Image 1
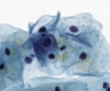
Papanicolaou-stained cervical cytology.
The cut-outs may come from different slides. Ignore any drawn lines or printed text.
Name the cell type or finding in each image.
Read as ASC-US.
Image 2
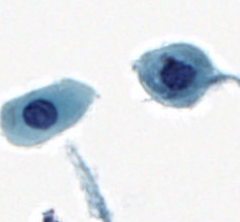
This shows squamous metaplasia.
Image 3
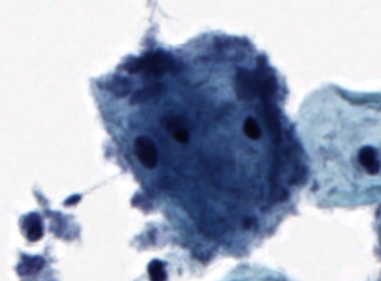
Seen here: Gardnerella vaginalis (category: organism).
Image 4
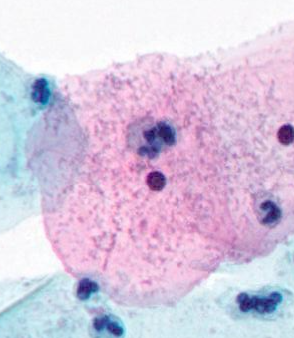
The finding here is superficial squamous cell(s).
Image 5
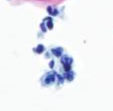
This shows neutrophil(s).